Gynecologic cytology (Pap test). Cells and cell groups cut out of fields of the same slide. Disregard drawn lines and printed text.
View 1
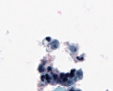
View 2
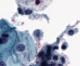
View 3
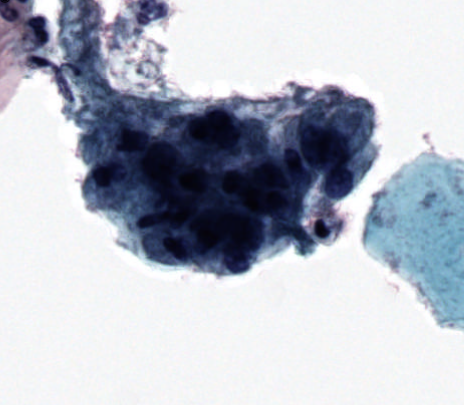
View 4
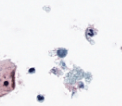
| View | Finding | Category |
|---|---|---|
| 1 | Trichomonas vaginalis | organism |
| 2 | Trichomonas vaginalis | organism |
| 3 | endocervical cell(s) | normal cellular component |
| 4 | Trichomonas vaginalis | organism |